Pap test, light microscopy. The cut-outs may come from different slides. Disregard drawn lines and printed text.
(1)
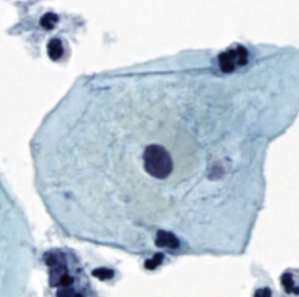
Interpretation: intermediate squamous cell(s).
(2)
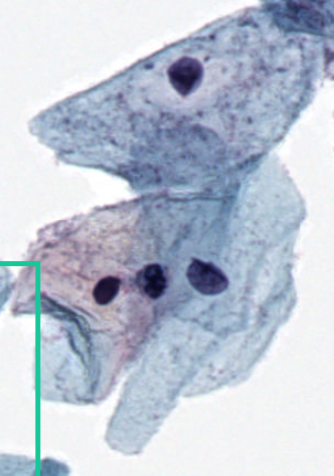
Intermediate squamous cell(s).
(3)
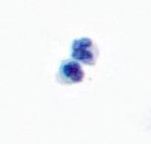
Polymorphonuclear neutrophil(s).
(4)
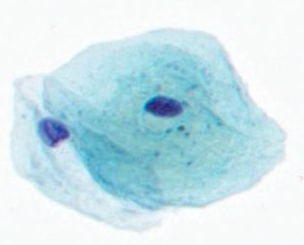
The finding here is superficial squamous cell(s).
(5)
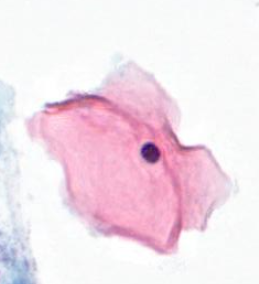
Seen here: superficial squamous cell(s) (category: normal cellular component).
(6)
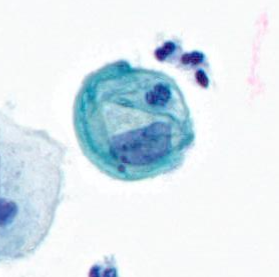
Interpretation: LSIL.
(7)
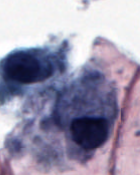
Endocervical glandular cell(s).
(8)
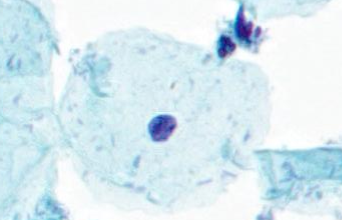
Read as intermediate squamous cell(s).